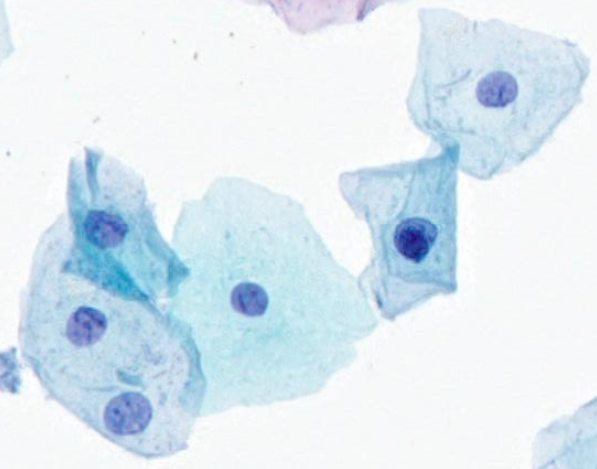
Gynecologic cytology (Pap test).
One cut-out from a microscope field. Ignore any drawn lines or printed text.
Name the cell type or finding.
Seen here: intermediate squamous cell(s) (category: normal cellular component).